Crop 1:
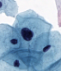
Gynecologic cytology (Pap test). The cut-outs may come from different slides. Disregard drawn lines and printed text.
The finding here is ASC-US.
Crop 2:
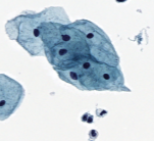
Seen here: intermediate squamous cell(s) (category: normal cellular component).
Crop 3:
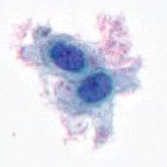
Atypical squamous cells, cannot exclude HSIL (ASC-H). Category: epithelial cell abnormality, squamous.
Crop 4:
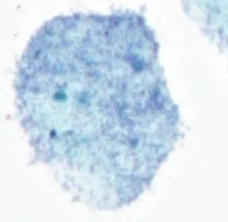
Gardnerella vaginalis (shift in flora suggestive of bacterial vaginosis).
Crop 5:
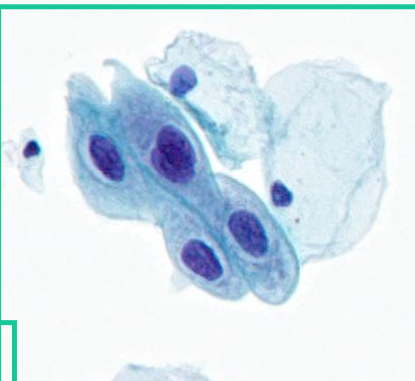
Read as low-grade squamous intraepithelial lesion (LSIL).
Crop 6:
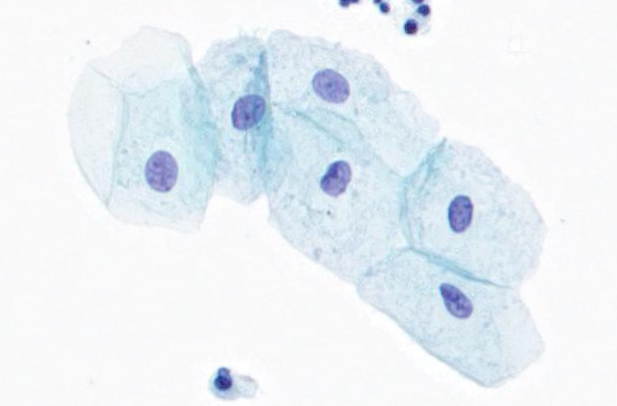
Read as intermediate squamous cell(s).
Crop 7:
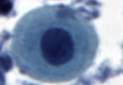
This shows parabasal cell(s).
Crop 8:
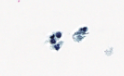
The finding here is polymorphonuclear neutrophil(s).